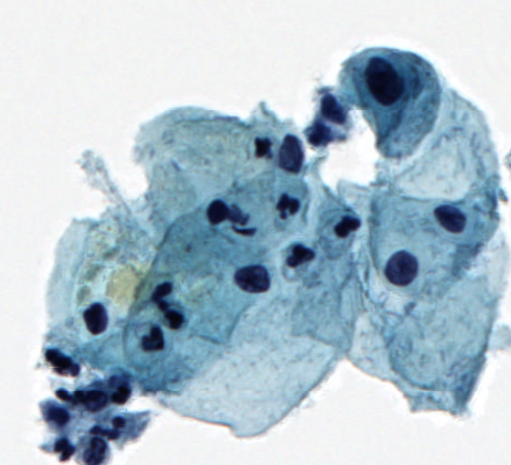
Cervical cytology, Papanicolaou stain.
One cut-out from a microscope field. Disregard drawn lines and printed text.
{"finding": "intermediate squamous cell(s)", "category": "normal cellular component"}